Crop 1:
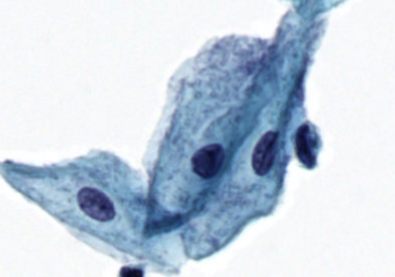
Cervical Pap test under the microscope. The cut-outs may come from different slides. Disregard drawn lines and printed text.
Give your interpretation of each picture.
Read as intermediate squamous cell(s).
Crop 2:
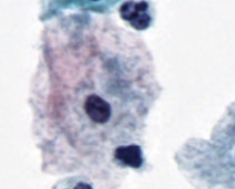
Read as Gardnerella vaginalis.
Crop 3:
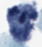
Seen here: Gardnerella vaginalis (category: organism).
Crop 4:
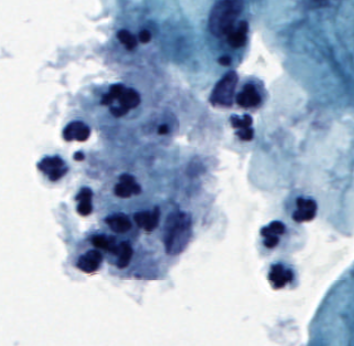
Read as neutrophil(s).
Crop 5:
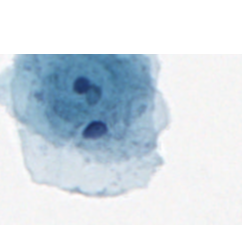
The finding here is intermediate squamous cell(s).